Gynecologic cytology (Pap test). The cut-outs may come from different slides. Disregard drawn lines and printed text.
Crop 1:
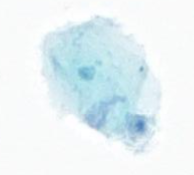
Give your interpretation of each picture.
This shows superficial squamous cell(s).
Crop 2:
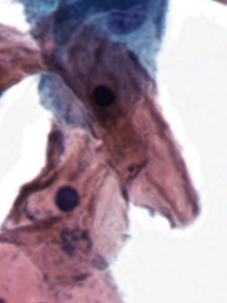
Read as superficial squamous cell(s).
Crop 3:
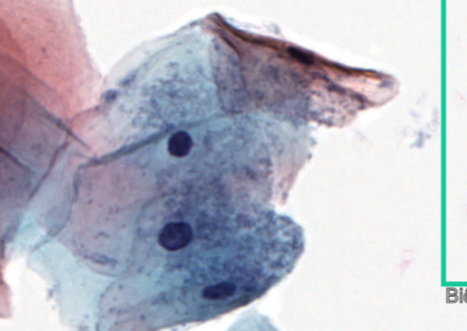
This shows intermediate squamous cell(s).
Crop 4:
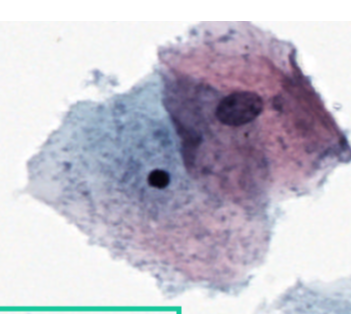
Seen here: Gardnerella vaginalis (category: organism).
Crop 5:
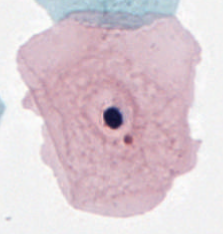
Superficial squamous cell(s). Category: normal cellular component.